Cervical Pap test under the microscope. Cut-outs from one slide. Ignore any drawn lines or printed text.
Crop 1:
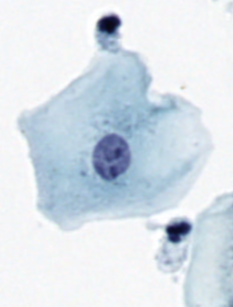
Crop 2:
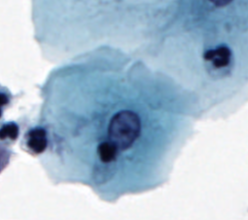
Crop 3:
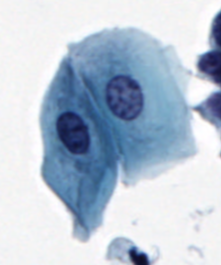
Crop 1: intermediate squamous cell(s)
Crop 2: intermediate squamous cell(s)
Crop 3: intermediate squamous cell(s)